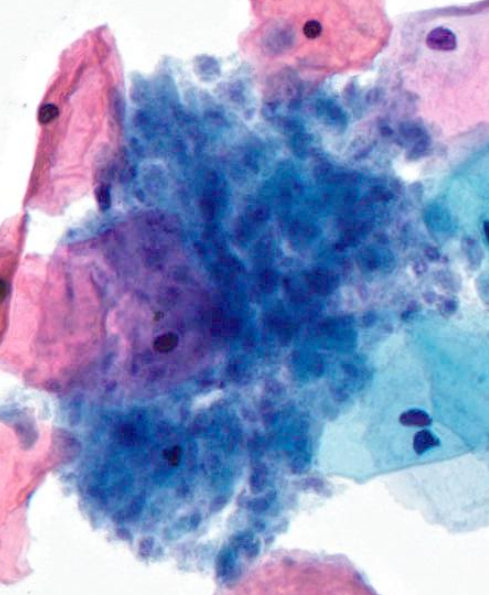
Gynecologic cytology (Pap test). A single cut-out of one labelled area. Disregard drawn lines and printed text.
Trichomonas vaginalis.